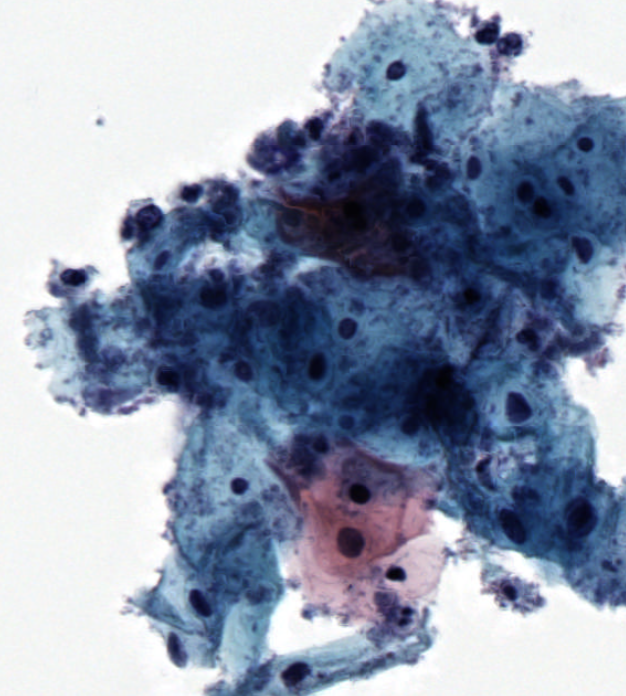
Pap test, light microscopy.
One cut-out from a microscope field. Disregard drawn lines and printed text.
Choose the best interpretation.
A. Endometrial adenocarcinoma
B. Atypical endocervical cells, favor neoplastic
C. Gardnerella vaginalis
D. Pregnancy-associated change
C. Gardnerella vaginalis